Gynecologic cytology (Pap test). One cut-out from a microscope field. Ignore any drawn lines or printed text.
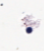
{"finding": "lymphocyte(s)"}